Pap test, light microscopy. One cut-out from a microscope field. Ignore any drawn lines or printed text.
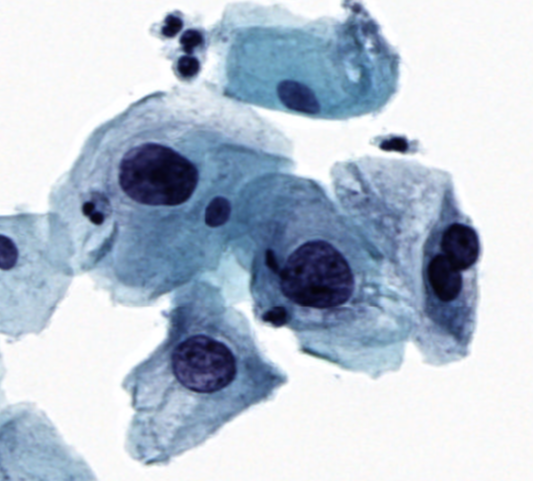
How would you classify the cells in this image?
This shows low-grade squamous intraepithelial lesion (LSIL).